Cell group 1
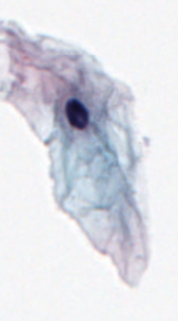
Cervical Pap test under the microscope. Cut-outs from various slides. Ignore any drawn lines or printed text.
Read as superficial squamous cell(s).
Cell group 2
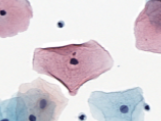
Superficial squamous cell(s). Category: normal cellular component.
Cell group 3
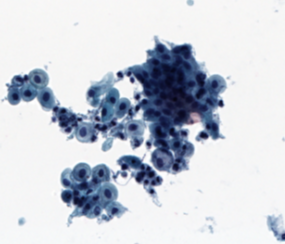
Read as squamous metaplasia.
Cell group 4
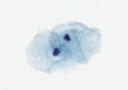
The finding here is superficial squamous cell(s).
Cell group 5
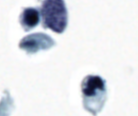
Polymorphonuclear neutrophil(s).